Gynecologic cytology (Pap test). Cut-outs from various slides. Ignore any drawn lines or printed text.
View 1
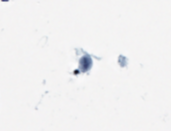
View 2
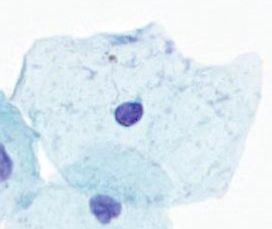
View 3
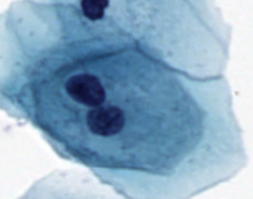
{"view_1": "Trichomonas vaginalis", "view_2": "LSIL", "view_3": "intermediate squamous cell(s)"}